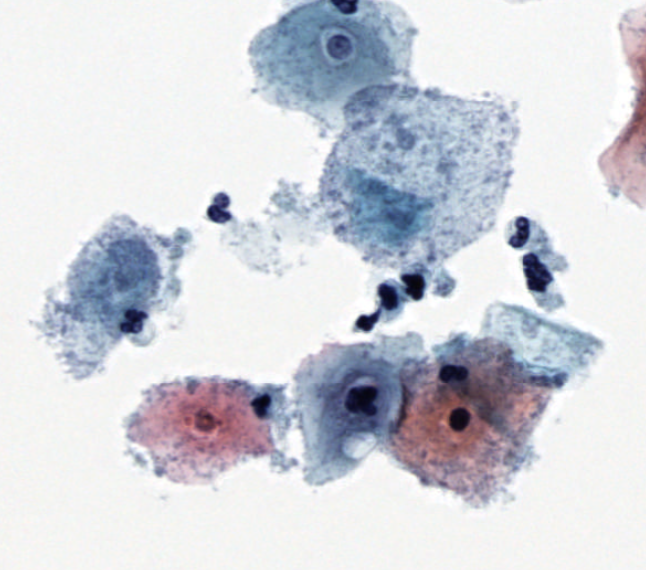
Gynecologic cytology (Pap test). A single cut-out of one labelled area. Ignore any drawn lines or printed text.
Seen here: Gardnerella vaginalis (category: organism).